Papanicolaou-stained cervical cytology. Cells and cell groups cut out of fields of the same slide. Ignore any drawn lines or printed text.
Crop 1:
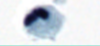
The finding here is neutrophil(s).
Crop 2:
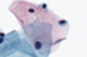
Read as superficial squamous cell(s).
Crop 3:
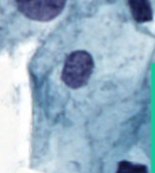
Interpretation: intermediate squamous cell(s).